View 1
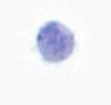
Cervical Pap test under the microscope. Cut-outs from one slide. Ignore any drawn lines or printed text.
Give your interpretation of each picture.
Read as lymphocyte(s).
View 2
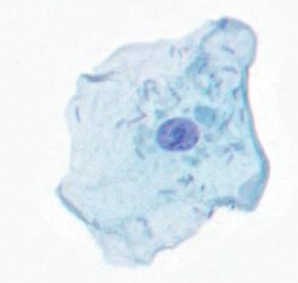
This shows intermediate squamous cell(s).
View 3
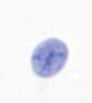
Read as lymphocyte(s).
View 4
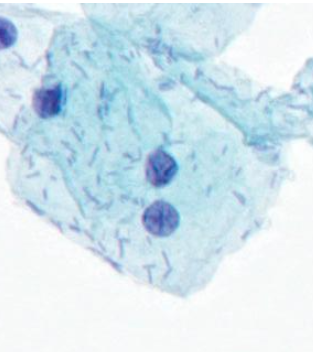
Intermediate squamous cell(s). Category: normal cellular component.
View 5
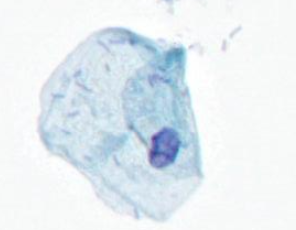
Interpretation: intermediate squamous cell(s).